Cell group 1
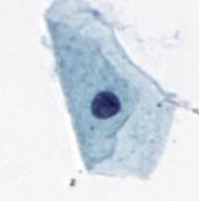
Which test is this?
Papanicolaou-stained cervical cytology.
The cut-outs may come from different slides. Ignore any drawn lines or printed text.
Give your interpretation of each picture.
Intermediate squamous cell(s). Category: normal cellular component.
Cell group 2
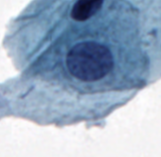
Seen here: atypical squamous cells of undetermined significance (ASC-US) (category: epithelial cell abnormality, squamous).
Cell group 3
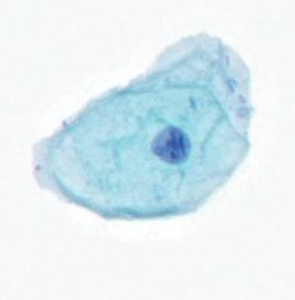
Intermediate squamous cell(s). Category: normal cellular component.
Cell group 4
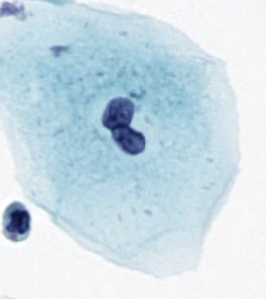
Intermediate squamous cell(s). Category: normal cellular component.